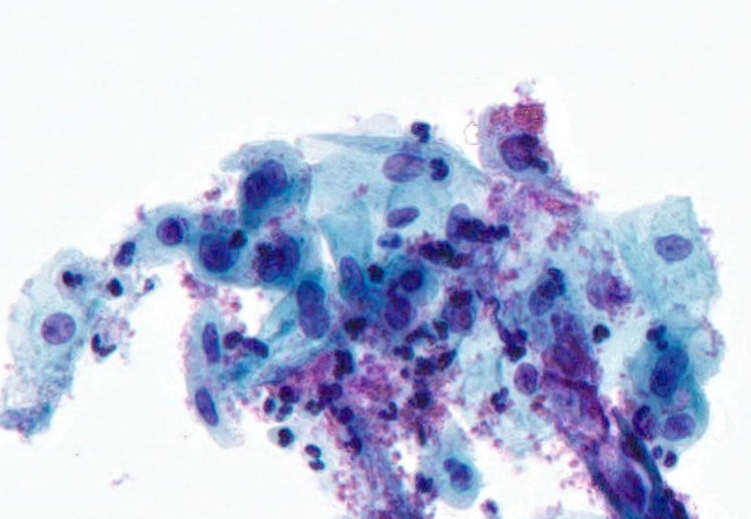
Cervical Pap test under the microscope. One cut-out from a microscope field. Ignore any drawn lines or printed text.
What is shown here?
Squamous metaplasia.